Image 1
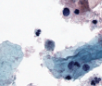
Papanicolaou-stained cervical cytology.
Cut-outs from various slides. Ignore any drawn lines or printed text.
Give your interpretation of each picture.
The finding here is Trichomonas vaginalis.
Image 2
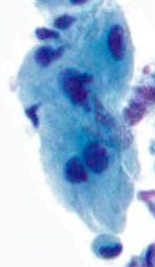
Read as squamous metaplasia.
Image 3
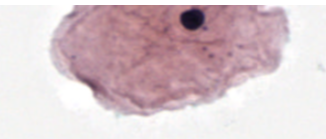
This shows superficial squamous cell(s).
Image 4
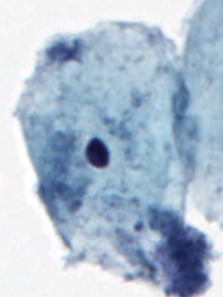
Superficial squamous cell(s).
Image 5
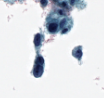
High-grade squamous intraepithelial lesion (HSIL).
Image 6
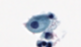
The finding here is parabasal cell(s).
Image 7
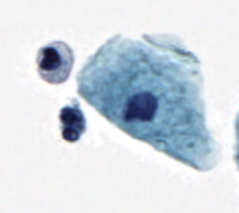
Seen here: intermediate squamous cell(s) (category: normal cellular component).
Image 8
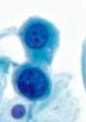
This shows high-grade squamous intraepithelial lesion (HSIL).